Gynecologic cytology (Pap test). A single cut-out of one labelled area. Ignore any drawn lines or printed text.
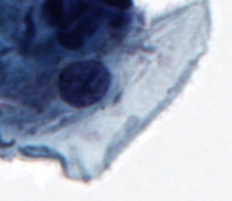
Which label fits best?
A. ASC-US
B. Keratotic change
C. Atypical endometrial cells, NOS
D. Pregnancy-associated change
A. ASC-US